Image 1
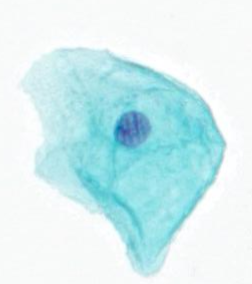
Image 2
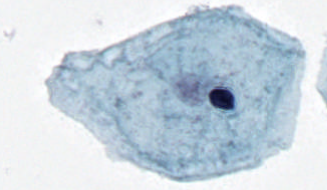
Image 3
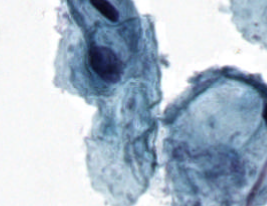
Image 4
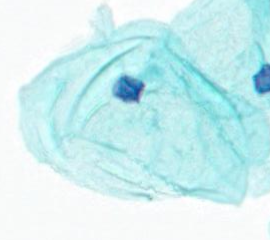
Papanicolaou-stained cervical cytology.
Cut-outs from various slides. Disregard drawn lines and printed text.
Image 1: intermediate squamous cell(s)
Image 2: superficial squamous cell(s)
Image 3: intermediate squamous cell(s)
Image 4: intermediate squamous cell(s)